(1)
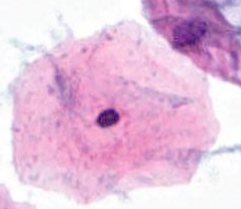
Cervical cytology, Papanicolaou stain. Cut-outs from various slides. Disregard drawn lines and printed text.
{"finding": "superficial squamous cell(s)", "category": "normal cellular component"}
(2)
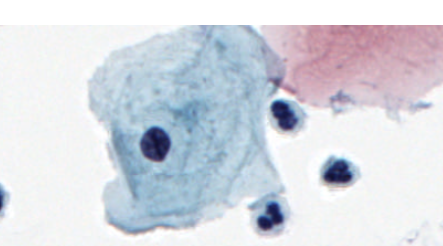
{"finding": "intermediate squamous cell(s)", "category": "normal cellular component"}